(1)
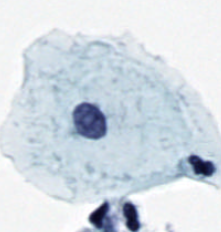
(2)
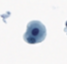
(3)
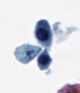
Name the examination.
Cervical Pap test under the microscope.
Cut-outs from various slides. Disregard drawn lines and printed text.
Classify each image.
Image 1: intermediate squamous cell(s)
Image 2: squamous metaplasia
Image 3: atypical squamous cells, cannot exclude HSIL (ASC-H)